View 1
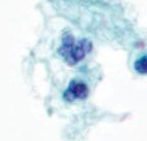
Gynecologic cytology (Pap test).
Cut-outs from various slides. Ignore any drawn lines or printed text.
The finding here is neutrophil(s).
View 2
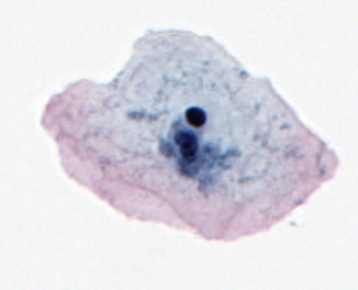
This shows superficial squamous cell(s).
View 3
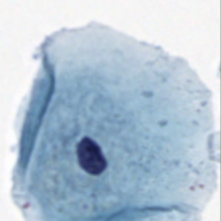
The finding here is intermediate squamous cell(s).